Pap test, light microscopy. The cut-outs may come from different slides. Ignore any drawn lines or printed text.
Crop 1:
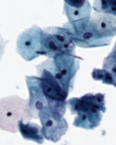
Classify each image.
Seen here: Candida spp. (category: organism).
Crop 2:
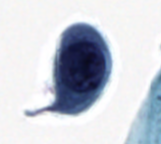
The finding here is ASC-US.